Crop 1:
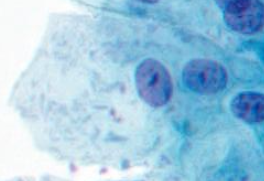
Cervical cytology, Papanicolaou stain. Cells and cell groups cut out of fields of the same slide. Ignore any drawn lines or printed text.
Finding: Gardnerella vaginalis
Category: organism
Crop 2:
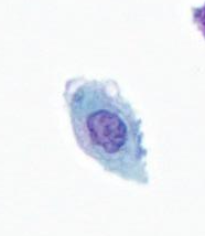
Finding: atypical squamous cells, cannot exclude HSIL (ASC-H)
Category: epithelial cell abnormality, squamous